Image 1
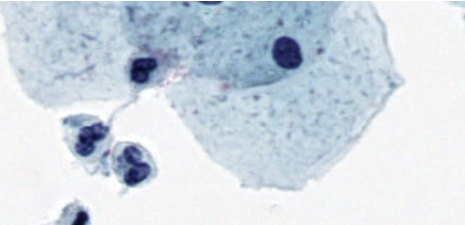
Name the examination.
Papanicolaou-stained cervical cytology.
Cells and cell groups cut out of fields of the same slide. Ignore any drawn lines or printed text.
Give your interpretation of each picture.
Seen here: superficial squamous cell(s) (category: normal cellular component).
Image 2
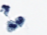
The finding here is neutrophil(s).
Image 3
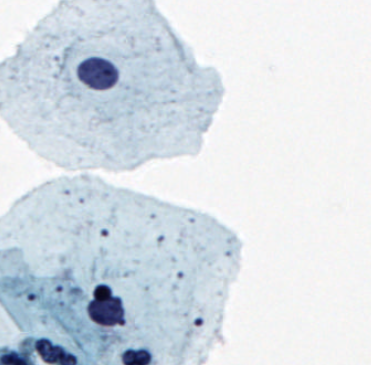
This shows intermediate squamous cell(s).
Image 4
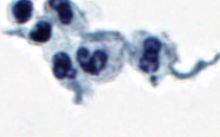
Interpretation: neutrophil(s).